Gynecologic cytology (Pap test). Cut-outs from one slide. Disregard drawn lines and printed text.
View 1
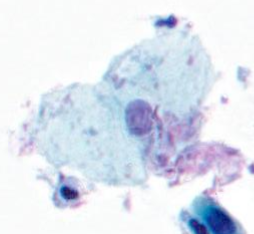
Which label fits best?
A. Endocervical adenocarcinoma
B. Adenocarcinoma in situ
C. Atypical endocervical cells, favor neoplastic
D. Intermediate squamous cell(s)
D. Intermediate squamous cell(s)
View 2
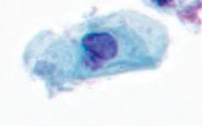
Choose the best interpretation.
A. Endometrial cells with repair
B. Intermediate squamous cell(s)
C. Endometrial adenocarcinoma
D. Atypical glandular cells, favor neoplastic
B. Intermediate squamous cell(s)
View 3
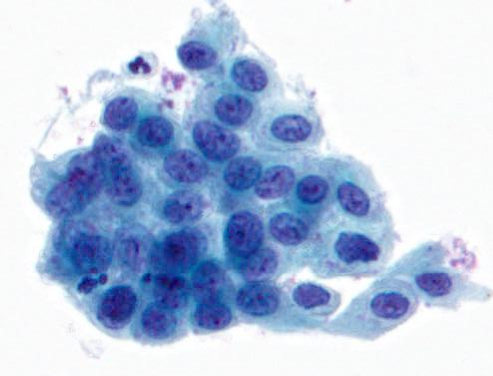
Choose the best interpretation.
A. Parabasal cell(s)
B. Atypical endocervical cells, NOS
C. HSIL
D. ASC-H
A. Parabasal cell(s)